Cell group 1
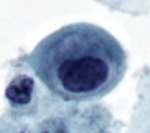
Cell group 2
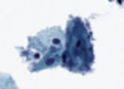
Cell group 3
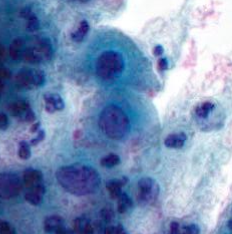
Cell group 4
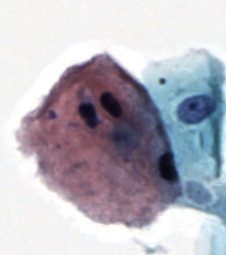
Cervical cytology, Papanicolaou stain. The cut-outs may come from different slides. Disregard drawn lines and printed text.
Cell group 1: low-grade squamous intraepithelial lesion (LSIL)
Cell group 2: shift in flora suggestive of bacterial vaginosis
Cell group 3: squamous metaplasia
Cell group 4: superficial squamous cell(s)